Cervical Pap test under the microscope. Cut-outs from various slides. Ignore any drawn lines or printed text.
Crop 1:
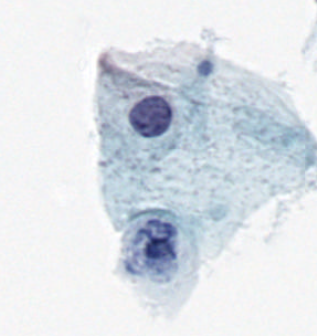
Intermediate squamous cell(s).
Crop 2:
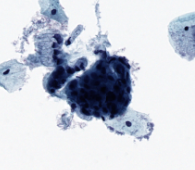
Seen here: endocervical glandular cell(s) (category: normal cellular component).
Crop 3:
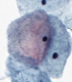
Shift in flora suggestive of bacterial vaginosis. Category: organism.
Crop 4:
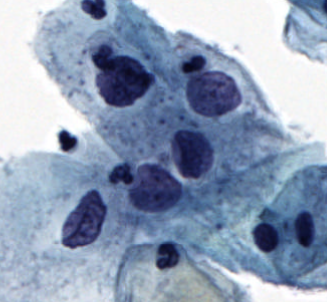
LSIL.
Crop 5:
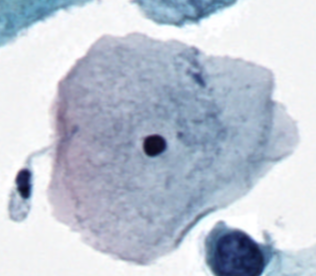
This shows superficial squamous cell(s).
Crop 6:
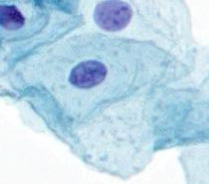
Intermediate squamous cell(s). Category: normal cellular component.
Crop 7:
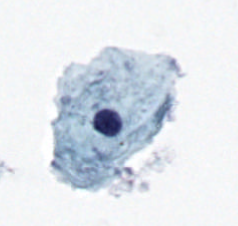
Seen here: intermediate squamous cell(s) (category: normal cellular component).
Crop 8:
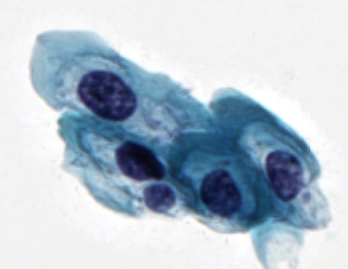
Seen here: LSIL (category: epithelial cell abnormality, squamous).